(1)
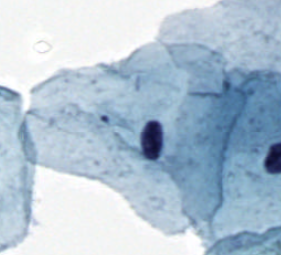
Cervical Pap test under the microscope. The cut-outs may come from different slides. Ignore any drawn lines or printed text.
Intermediate squamous cell(s).
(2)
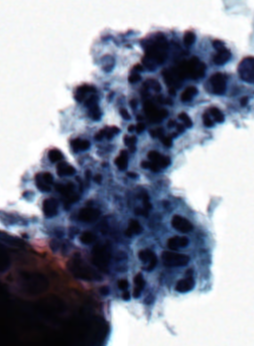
Read as polymorphonuclear neutrophil(s).
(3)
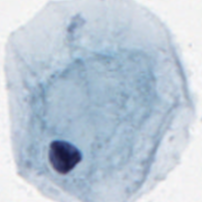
Seen here: intermediate squamous cell(s) (category: normal cellular component).
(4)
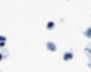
The finding here is Trichomonas vaginalis.
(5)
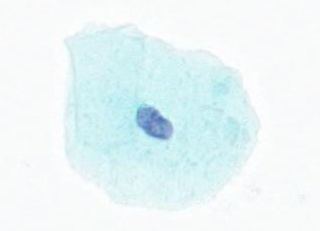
Intermediate squamous cell(s).